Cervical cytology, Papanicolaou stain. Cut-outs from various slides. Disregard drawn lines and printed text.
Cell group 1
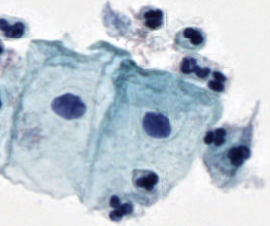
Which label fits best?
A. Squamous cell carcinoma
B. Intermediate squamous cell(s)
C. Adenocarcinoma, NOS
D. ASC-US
B. Intermediate squamous cell(s)
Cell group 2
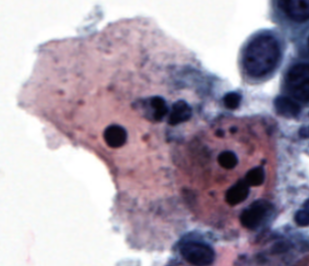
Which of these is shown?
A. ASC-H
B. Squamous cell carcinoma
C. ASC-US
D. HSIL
D. HSIL